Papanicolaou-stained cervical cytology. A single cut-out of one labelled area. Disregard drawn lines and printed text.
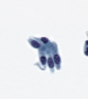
The finding here is endocervical cell(s).